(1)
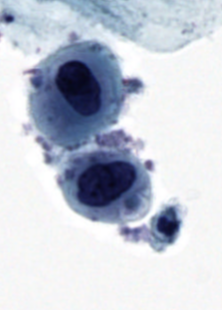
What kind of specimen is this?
Cervical Pap test under the microscope.
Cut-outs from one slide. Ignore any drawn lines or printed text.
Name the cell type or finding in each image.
Read as HSIL.
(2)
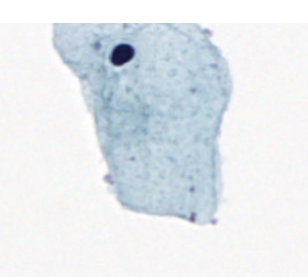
Seen here: superficial squamous cell(s) (category: normal cellular component).